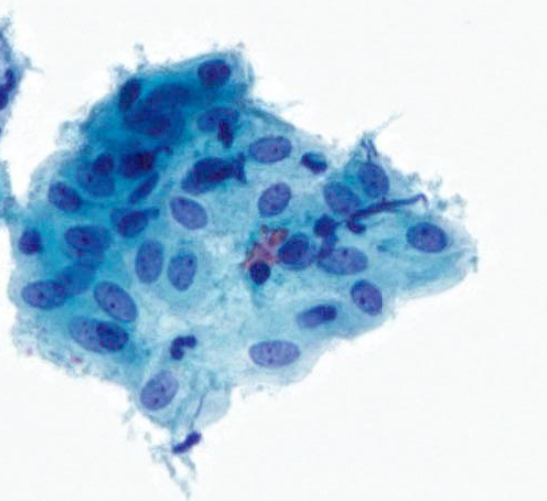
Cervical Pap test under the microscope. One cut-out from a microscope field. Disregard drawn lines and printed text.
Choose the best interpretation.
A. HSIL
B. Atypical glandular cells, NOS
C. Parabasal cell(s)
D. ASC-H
C. Parabasal cell(s)